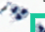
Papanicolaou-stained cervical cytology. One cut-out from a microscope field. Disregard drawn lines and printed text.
This shows polymorphonuclear neutrophil(s).